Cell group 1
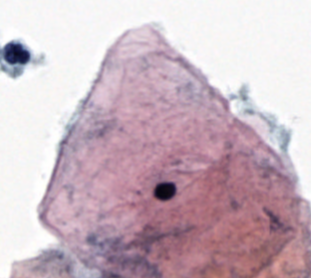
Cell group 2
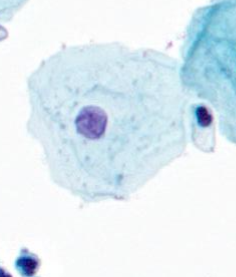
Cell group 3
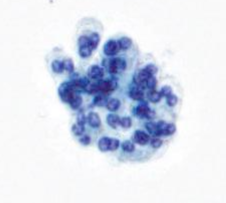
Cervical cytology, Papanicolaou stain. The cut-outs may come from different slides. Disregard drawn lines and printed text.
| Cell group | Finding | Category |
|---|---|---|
| 1 | superficial squamous cell(s) | normal cellular component |
| 2 | intermediate squamous cell(s) | normal cellular component |
| 3 | neutrophil(s) | - |